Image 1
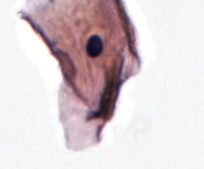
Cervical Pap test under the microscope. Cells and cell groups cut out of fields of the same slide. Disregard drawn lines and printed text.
Finding: superficial squamous cell(s)
Category: normal cellular component
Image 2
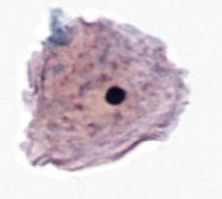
Finding: superficial squamous cell(s)
Category: normal cellular component
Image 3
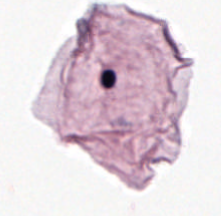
Finding: superficial squamous cell(s)
Category: normal cellular component
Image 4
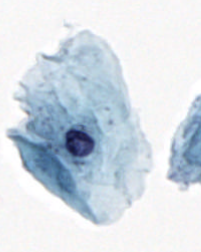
Finding: intermediate squamous cell(s)
Category: normal cellular component